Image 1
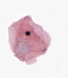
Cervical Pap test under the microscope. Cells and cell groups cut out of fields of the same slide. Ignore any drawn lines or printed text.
Interpretation: superficial squamous cell(s).
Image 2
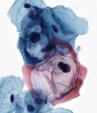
Low-grade squamous intraepithelial lesion (LSIL). Category: epithelial cell abnormality, squamous.
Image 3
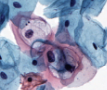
This shows low-grade squamous intraepithelial lesion (LSIL).
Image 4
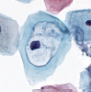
Low-grade squamous intraepithelial lesion (LSIL). Category: epithelial cell abnormality, squamous.
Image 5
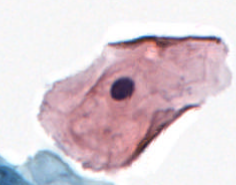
Superficial squamous cell(s). Category: normal cellular component.
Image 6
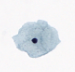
Seen here: intermediate squamous cell(s) (category: normal cellular component).